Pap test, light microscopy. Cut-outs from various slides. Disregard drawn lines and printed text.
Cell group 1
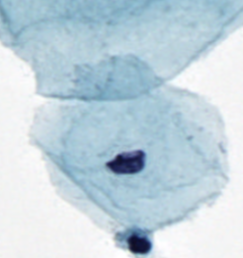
Finding: intermediate squamous cell(s)
Category: normal cellular component
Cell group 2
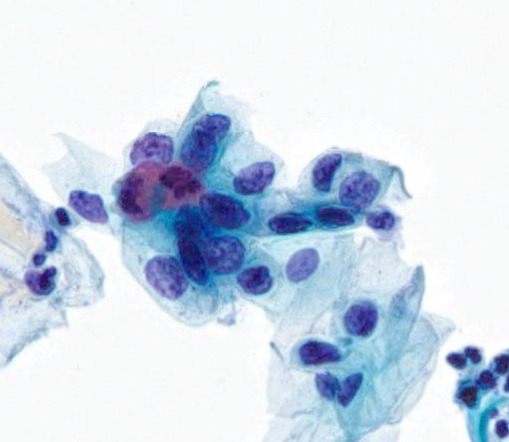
Finding: HSIL
Category: epithelial cell abnormality, squamous
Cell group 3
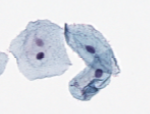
Finding: intermediate squamous cell(s)
Category: normal cellular component
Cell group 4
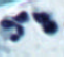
Finding: neutrophil(s)
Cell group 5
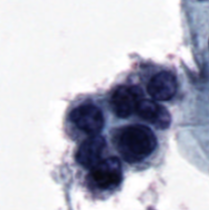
Finding: squamous metaplasia
Category: non-neoplastic finding
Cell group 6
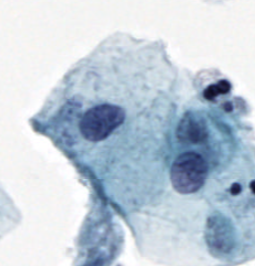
Finding: intermediate squamous cell(s)
Category: normal cellular component